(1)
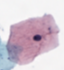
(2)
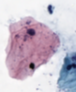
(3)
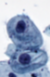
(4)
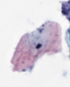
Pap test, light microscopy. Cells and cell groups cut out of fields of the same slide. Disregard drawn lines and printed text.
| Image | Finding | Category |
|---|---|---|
| 1 | superficial squamous cell(s) | normal cellular component |
| 2 | superficial squamous cell(s) | normal cellular component |
| 3 | ASC-US | epithelial cell abnormality, squamous |
| 4 | superficial squamous cell(s) | normal cellular component |